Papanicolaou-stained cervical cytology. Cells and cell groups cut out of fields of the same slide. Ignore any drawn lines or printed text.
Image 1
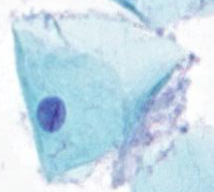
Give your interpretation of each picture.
Intermediate squamous cell(s). Category: normal cellular component.
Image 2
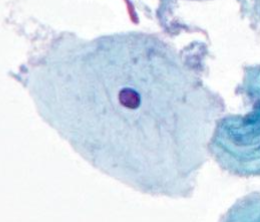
Seen here: intermediate squamous cell(s) (category: normal cellular component).
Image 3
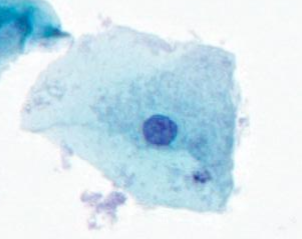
This shows intermediate squamous cell(s).